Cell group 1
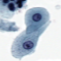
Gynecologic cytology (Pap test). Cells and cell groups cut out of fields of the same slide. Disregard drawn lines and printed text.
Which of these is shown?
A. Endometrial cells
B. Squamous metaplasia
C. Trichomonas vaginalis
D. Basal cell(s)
B. Squamous metaplasia
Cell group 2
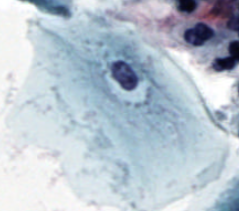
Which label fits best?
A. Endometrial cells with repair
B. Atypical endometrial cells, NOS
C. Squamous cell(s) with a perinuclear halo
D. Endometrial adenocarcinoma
C. Squamous cell(s) with a perinuclear halo